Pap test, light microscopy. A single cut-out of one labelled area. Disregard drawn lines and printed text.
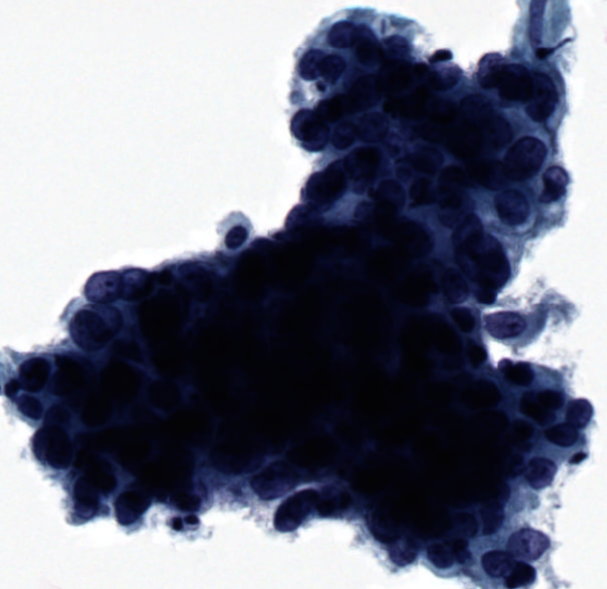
Read as HSIL.